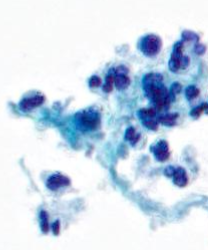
Pap test, light microscopy.
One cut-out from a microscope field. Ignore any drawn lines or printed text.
Finding: neutrophil(s)